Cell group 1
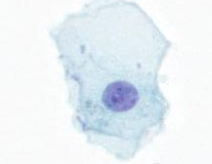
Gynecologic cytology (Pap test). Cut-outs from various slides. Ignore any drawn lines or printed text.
Intermediate squamous cell(s). Category: normal cellular component.
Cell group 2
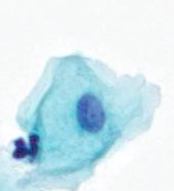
Seen here: intermediate squamous cell(s) (category: normal cellular component).
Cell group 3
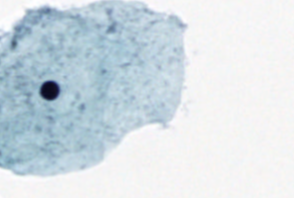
This shows superficial squamous cell(s).
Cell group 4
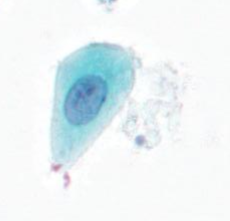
This shows squamous metaplasia.
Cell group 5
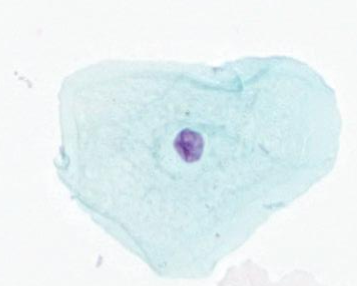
Seen here: intermediate squamous cell(s) (category: normal cellular component).
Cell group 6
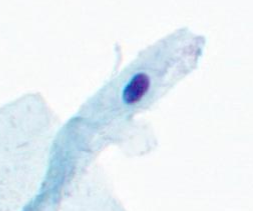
ASC-US. Category: epithelial cell abnormality, squamous.
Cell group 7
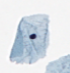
Intermediate squamous cell(s). Category: normal cellular component.
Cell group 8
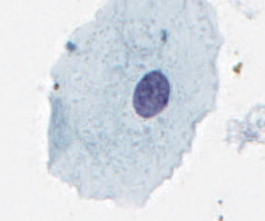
Seen here: intermediate squamous cell(s) (category: normal cellular component).